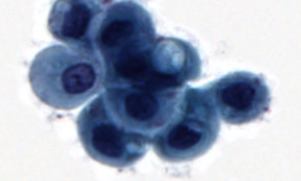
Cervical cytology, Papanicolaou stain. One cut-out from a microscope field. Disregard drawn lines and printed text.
The finding here is endocervical cell(s).